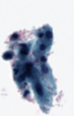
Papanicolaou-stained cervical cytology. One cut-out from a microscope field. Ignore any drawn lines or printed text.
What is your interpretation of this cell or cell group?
Read as squamous metaplasia.